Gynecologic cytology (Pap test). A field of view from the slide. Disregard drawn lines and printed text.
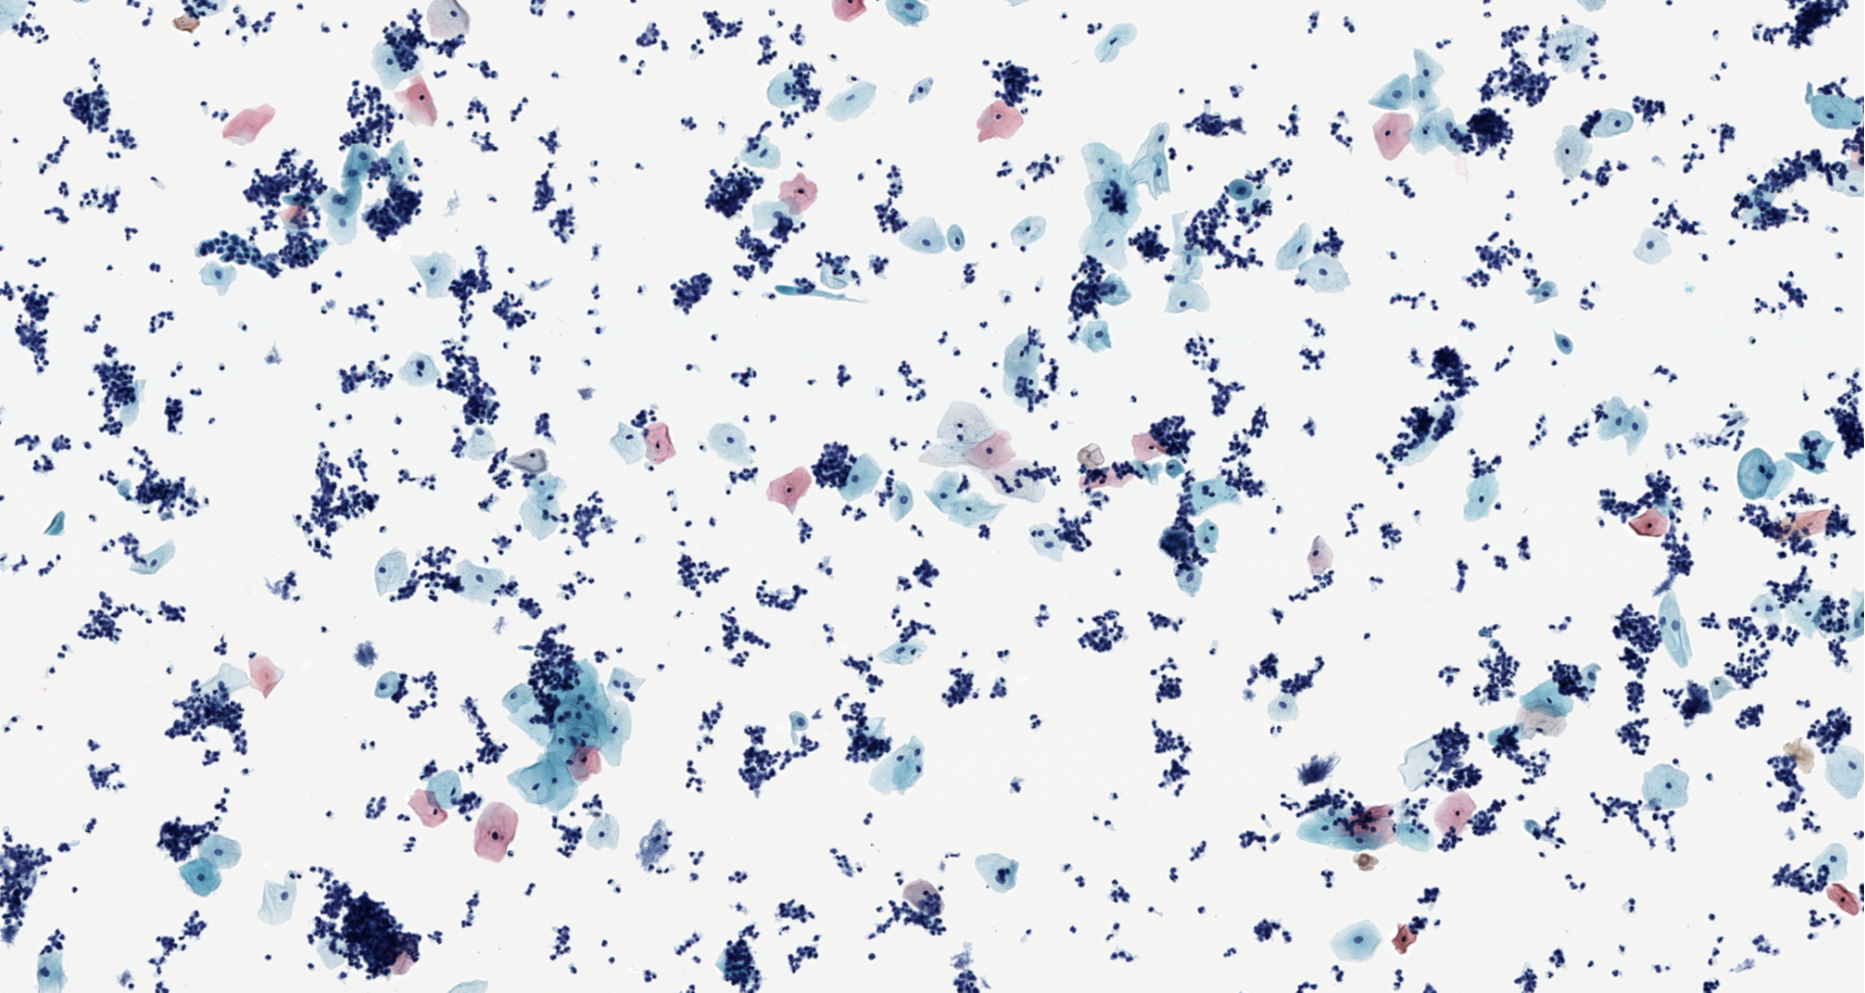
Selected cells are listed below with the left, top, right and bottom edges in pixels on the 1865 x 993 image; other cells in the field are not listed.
Parabasal cell(s) at left=1211, top=166, right=1264, bottom=209
Squamous metaplasia at left=1537, top=318, right=1583, bottom=369